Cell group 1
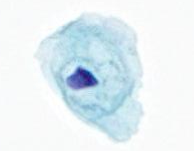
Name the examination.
Cervical cytology, Papanicolaou stain.
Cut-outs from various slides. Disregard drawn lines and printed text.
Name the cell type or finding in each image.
Read as intermediate squamous cell(s).
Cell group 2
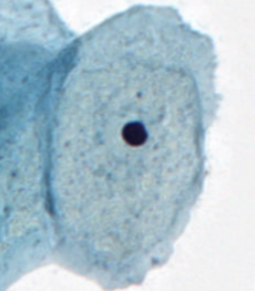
Seen here: superficial squamous cell(s) (category: normal cellular component).
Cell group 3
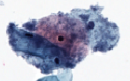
Seen here: shift in flora suggestive of bacterial vaginosis (category: organism).
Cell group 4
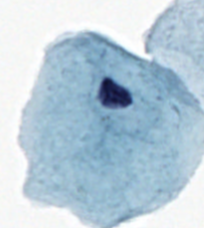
Seen here: intermediate squamous cell(s) (category: normal cellular component).
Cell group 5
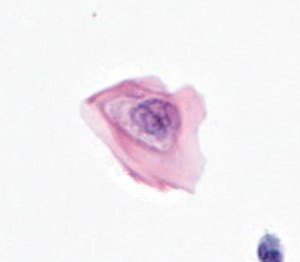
Atypical squamous cells of undetermined significance (ASC-US).
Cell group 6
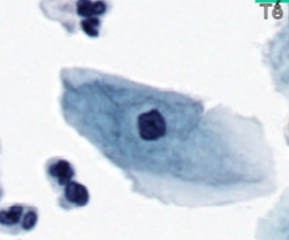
Read as intermediate squamous cell(s).